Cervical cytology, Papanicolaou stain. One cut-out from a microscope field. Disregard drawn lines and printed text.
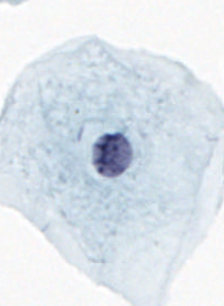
The finding here is intermediate squamous cell(s).